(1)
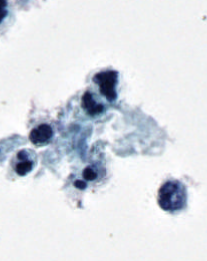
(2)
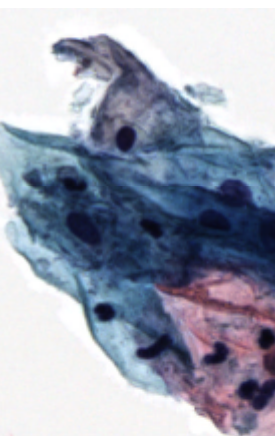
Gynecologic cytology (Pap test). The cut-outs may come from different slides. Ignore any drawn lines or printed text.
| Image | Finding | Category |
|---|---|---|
| 1 | neutrophil(s) | - |
| 2 | intermediate squamous cell(s) | normal cellular component |